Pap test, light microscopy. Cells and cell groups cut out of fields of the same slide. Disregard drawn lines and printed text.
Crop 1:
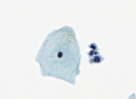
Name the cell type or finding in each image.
Superficial squamous cell(s).
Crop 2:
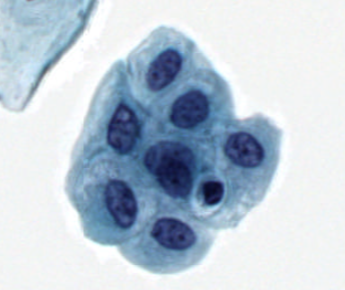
Squamous metaplasia. Category: non-neoplastic finding.
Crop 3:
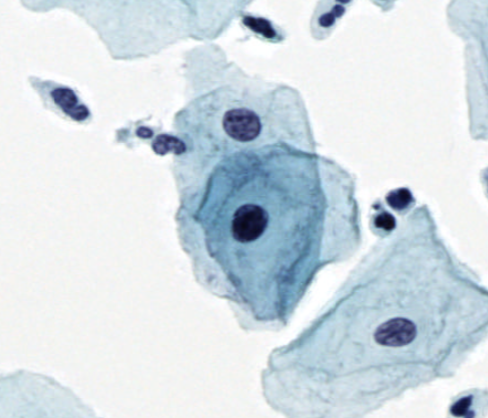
Interpretation: intermediate squamous cell(s).
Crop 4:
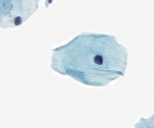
Seen here: intermediate squamous cell(s) (category: normal cellular component).
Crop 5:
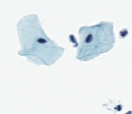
Read as intermediate squamous cell(s).
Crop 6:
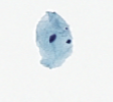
Interpretation: intermediate squamous cell(s).
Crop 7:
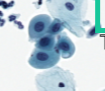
Seen here: squamous metaplasia (category: non-neoplastic finding).
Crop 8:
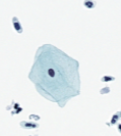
Interpretation: intermediate squamous cell(s).